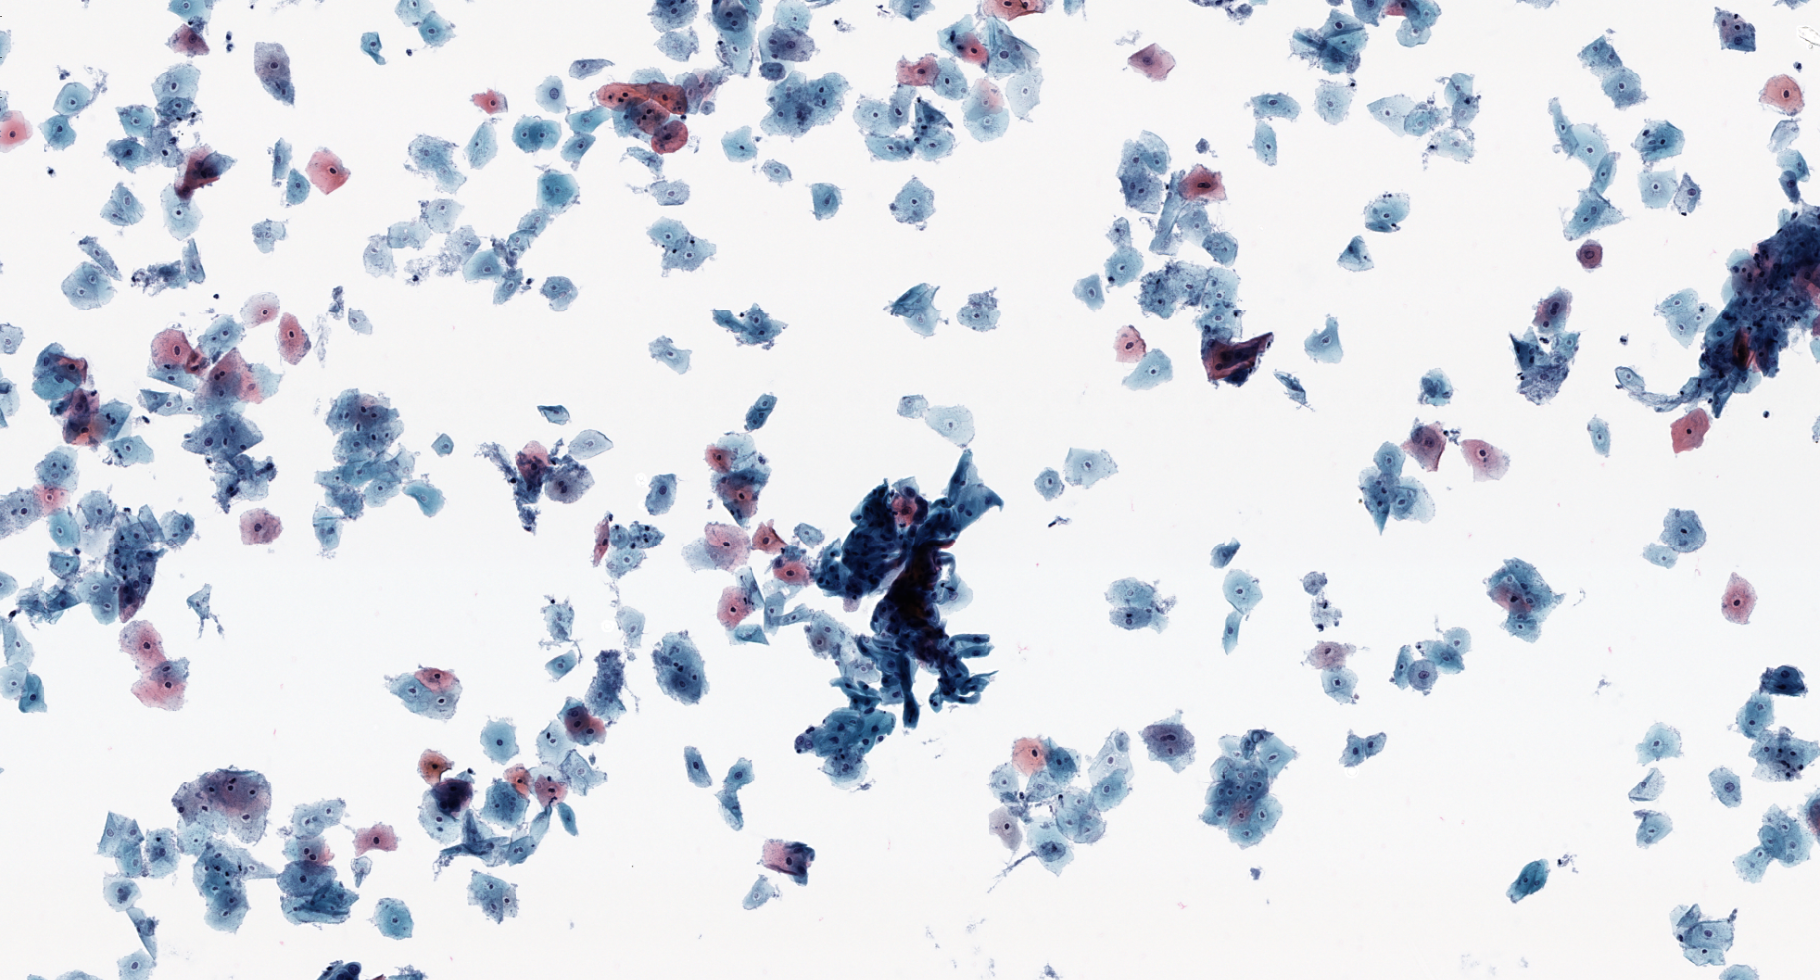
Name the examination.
Cervical cytology, Papanicolaou stain.
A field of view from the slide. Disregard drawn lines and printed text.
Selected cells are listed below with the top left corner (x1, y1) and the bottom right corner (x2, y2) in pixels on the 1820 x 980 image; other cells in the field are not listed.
- x1=635, y1=205, x2=731, y2=291: squamous cell(s) with a perinuclear halo
- x1=1058, y1=437, x2=1123, y2=496: squamous cell(s) with a perinuclear halo
- x1=1166, y1=723, x2=1338, y2=859: squamous cell(s) with a perinuclear halo